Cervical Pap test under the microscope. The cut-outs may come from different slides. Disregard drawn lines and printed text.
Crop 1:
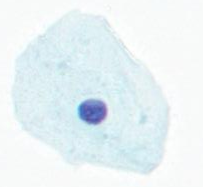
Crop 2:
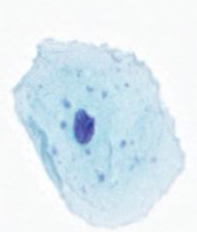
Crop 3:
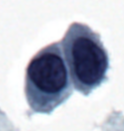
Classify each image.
Crop 1: intermediate squamous cell(s)
Crop 2: intermediate squamous cell(s)
Crop 3: HSIL